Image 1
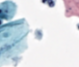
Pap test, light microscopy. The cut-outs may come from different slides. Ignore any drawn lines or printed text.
This shows Trichomonas vaginalis.
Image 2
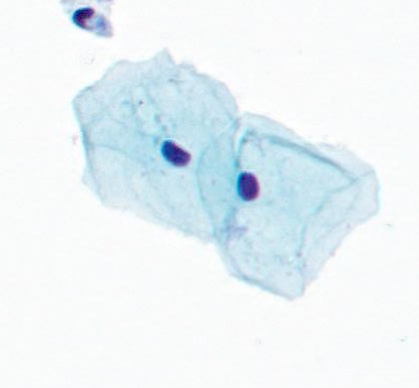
Seen here: superficial squamous cell(s) (category: normal cellular component).
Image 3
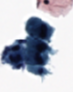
Endocervical glandular cell(s).
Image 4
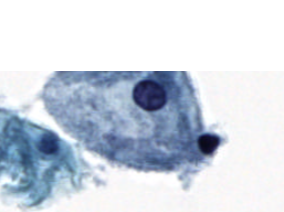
Squamous metaplasia.
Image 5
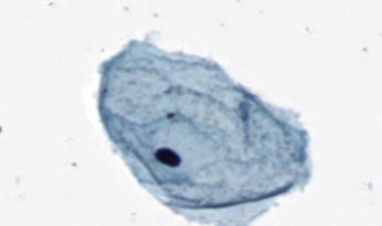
Superficial squamous cell(s). Category: normal cellular component.
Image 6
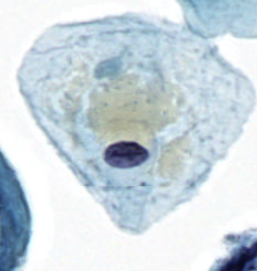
Read as intermediate squamous cell(s).